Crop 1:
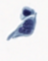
Pap test, light microscopy.
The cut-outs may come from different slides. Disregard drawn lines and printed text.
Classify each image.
Seen here: atypical squamous cells, cannot exclude HSIL (ASC-H) (category: epithelial cell abnormality, squamous).
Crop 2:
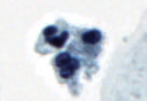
The finding here is neutrophil(s).
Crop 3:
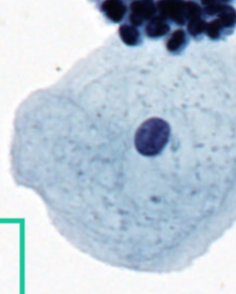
The finding here is intermediate squamous cell(s).
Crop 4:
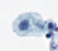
This shows parabasal cell(s).
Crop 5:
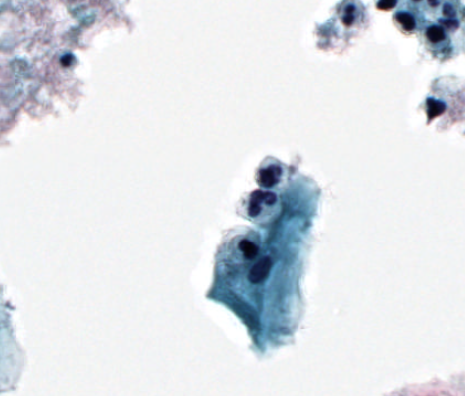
Interpretation: neutrophil(s).
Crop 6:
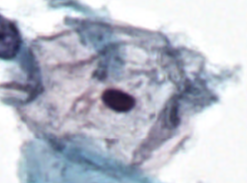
Superficial squamous cell(s). Category: normal cellular component.
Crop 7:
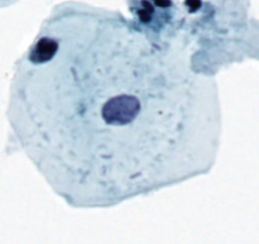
Intermediate squamous cell(s). Category: normal cellular component.
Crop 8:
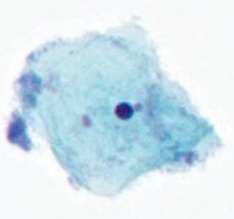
Seen here: superficial squamous cell(s) (category: normal cellular component).